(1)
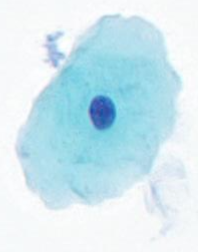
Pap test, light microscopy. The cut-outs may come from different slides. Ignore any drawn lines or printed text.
{"finding": "intermediate squamous cell(s)", "category": "normal cellular component"}
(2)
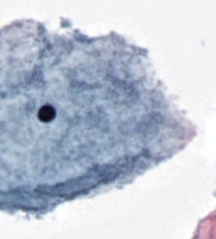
{"finding": "superficial squamous cell(s)", "category": "normal cellular component"}
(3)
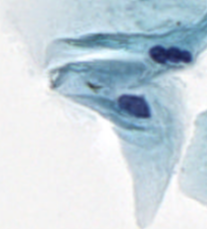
{"finding": "superficial squamous cell(s)", "category": "normal cellular component"}
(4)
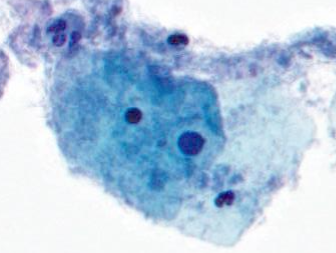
{"finding": "Gardnerella vaginalis", "category": "organism"}
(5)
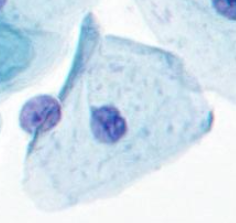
{"finding": "intermediate squamous cell(s)", "category": "normal cellular component"}